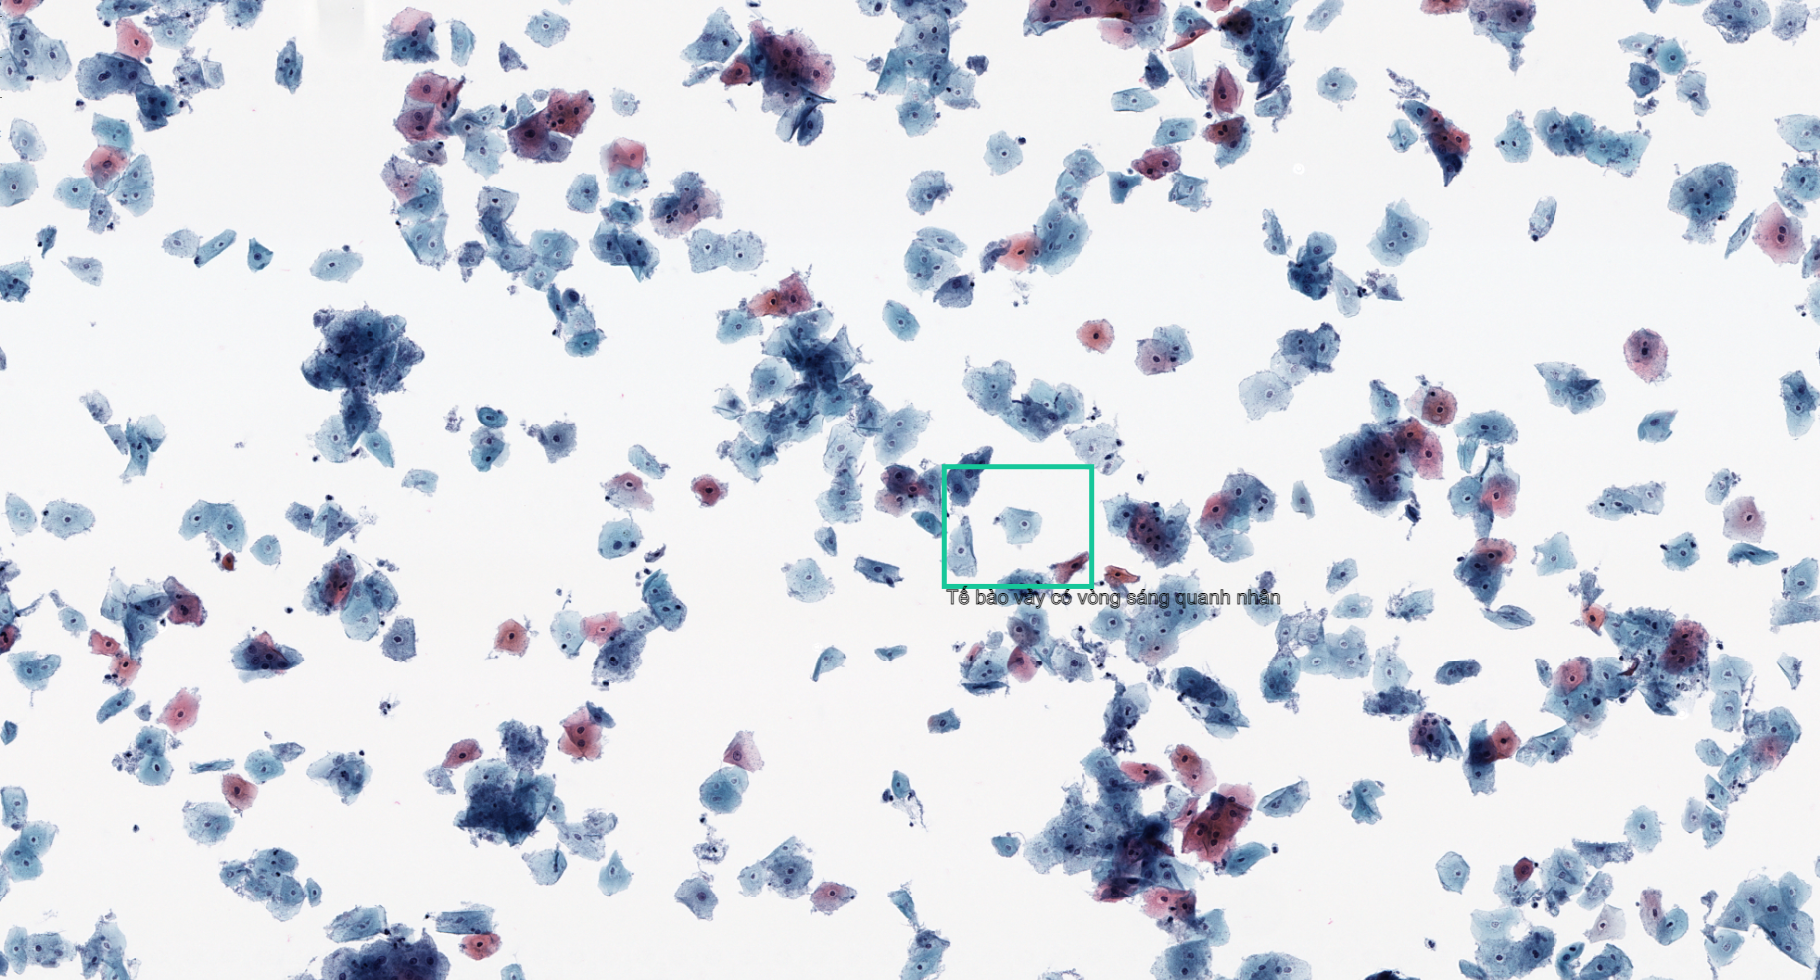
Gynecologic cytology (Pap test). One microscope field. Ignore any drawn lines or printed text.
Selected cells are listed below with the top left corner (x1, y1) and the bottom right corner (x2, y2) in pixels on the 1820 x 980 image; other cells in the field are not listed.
1. Squamous cell(s) with a perinuclear halo: x1=249, y1=192, x2=414, y2=333
2. Squamous cell(s) with a perinuclear halo: x1=559, y1=427, x2=696, y2=543
3. Squamous cell(s) with a perinuclear halo: x1=944, y1=467, x2=1092, y2=586
4. Squamous cell(s) with a perinuclear halo: x1=1672, y1=450, x2=1809, y2=585